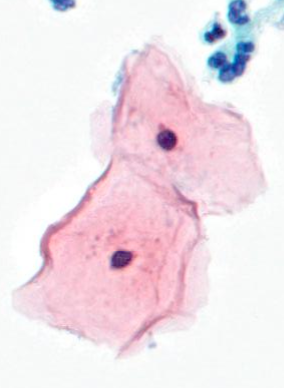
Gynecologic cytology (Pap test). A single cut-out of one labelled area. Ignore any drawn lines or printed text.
{"finding": "superficial squamous cell(s)", "category": "normal cellular component"}